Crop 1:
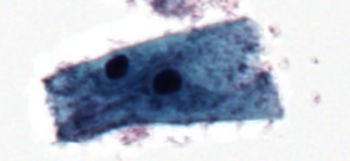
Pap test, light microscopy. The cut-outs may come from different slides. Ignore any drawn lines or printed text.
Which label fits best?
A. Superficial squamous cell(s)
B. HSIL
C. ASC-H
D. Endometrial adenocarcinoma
A. Superficial squamous cell(s)
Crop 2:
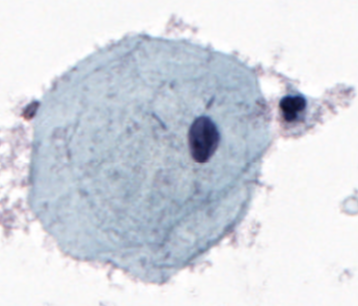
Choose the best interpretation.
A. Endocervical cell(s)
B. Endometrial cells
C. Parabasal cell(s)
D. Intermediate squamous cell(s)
D. Intermediate squamous cell(s)
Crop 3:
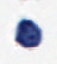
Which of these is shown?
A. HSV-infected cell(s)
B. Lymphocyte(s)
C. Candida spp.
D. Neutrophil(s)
B. Lymphocyte(s)